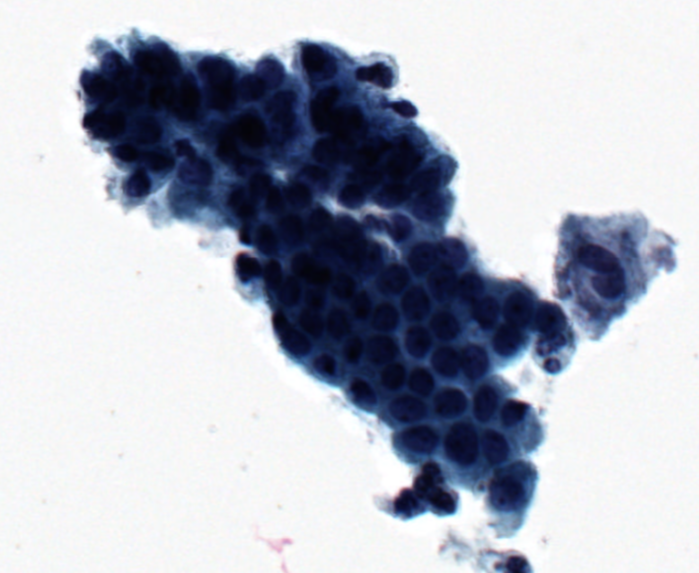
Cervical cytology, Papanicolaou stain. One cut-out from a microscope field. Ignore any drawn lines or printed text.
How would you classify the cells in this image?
This shows endocervical glandular cell(s).